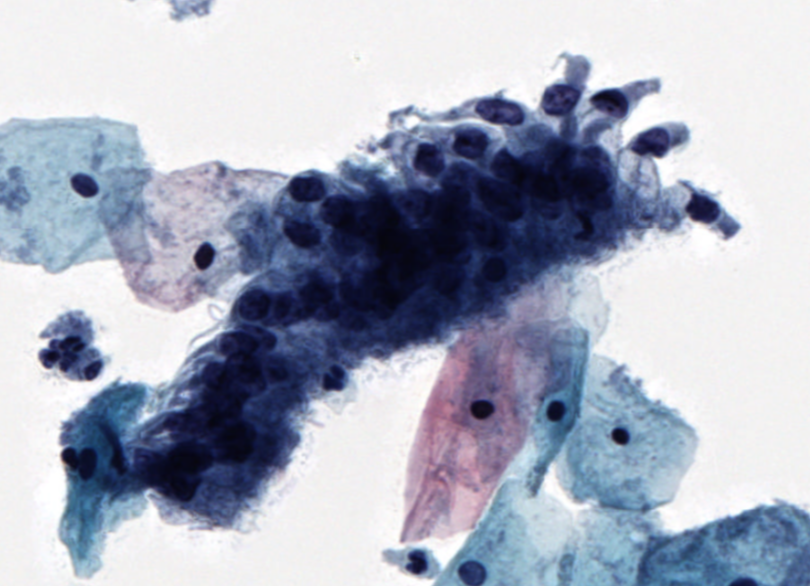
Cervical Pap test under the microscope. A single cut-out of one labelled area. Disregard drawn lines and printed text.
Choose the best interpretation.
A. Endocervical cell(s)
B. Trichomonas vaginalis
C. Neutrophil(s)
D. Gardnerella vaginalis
A. Endocervical cell(s)